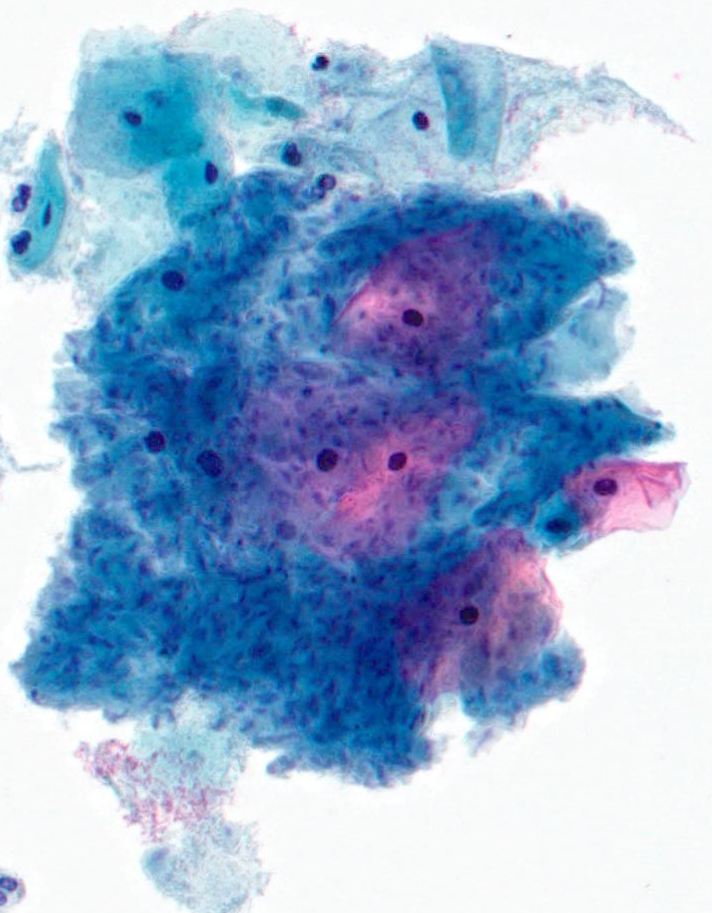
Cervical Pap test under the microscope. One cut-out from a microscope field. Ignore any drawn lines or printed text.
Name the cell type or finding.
This shows Trichomonas vaginalis.